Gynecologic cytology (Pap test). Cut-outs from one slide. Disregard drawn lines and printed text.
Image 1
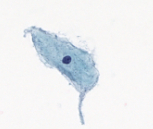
The finding here is intermediate squamous cell(s).
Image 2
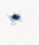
Read as polymorphonuclear neutrophil(s).
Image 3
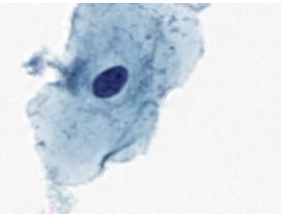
Intermediate squamous cell(s). Category: normal cellular component.
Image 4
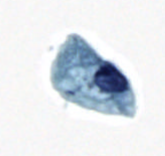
Seen here: intermediate squamous cell(s) (category: normal cellular component).
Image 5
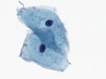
The finding here is intermediate squamous cell(s).